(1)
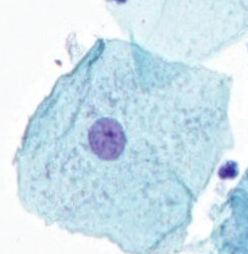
Pap test, light microscopy.
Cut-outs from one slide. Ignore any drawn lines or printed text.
Finding: intermediate squamous cell(s)
Category: normal cellular component
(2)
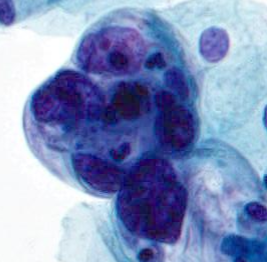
Finding: adenocarcinoma in situ (AIS)
Category: epithelial cell abnormality, glandular